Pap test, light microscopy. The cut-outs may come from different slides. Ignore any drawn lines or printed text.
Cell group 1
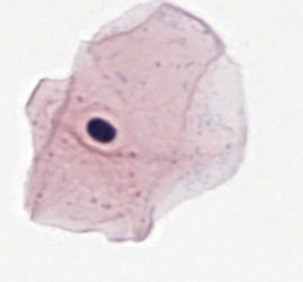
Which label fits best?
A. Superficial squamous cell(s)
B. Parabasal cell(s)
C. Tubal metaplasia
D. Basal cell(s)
A. Superficial squamous cell(s)
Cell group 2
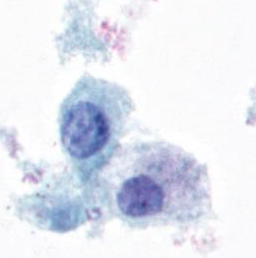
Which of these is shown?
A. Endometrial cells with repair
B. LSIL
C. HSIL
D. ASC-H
B. LSIL